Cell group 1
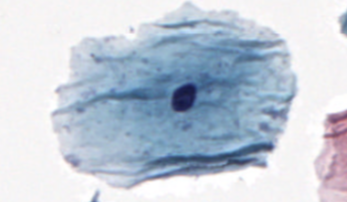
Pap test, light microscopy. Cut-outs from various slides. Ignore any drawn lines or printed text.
Finding: superficial squamous cell(s)
Category: normal cellular component
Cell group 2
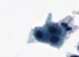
Finding: parabasal cell(s)
Category: normal cellular component
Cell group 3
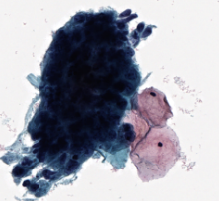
Finding: high-grade squamous intraepithelial lesion (HSIL)
Category: epithelial cell abnormality, squamous